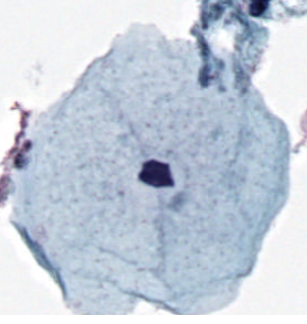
Gynecologic cytology (Pap test).
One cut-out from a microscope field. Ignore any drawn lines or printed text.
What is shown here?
Interpretation: superficial squamous cell(s).